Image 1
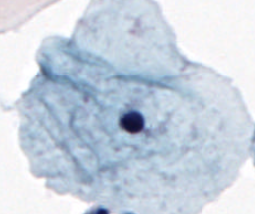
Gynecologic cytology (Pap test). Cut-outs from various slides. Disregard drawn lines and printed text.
Superficial squamous cell(s).
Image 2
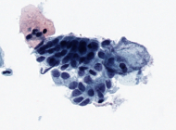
The finding here is endocervical glandular cell(s).
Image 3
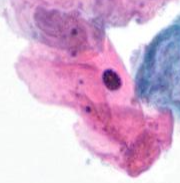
Superficial squamous cell(s).
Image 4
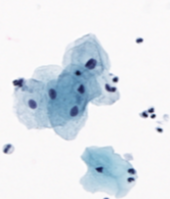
Seen here: intermediate squamous cell(s) (category: normal cellular component).